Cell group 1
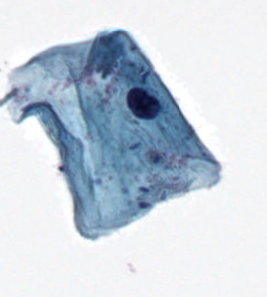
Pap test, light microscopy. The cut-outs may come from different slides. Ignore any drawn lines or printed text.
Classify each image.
Seen here: intermediate squamous cell(s) (category: normal cellular component).
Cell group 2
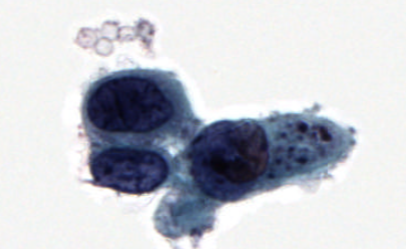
The finding here is high-grade squamous intraepithelial lesion (HSIL).
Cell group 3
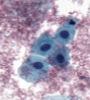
Interpretation: squamous metaplasia.
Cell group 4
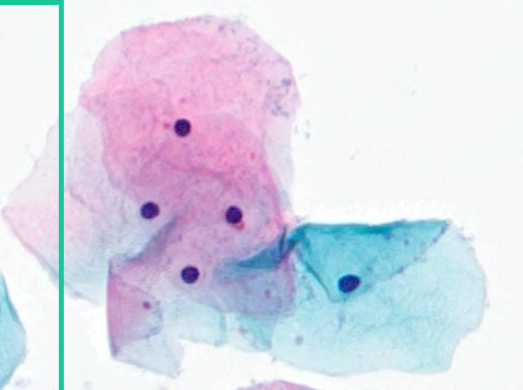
Interpretation: superficial squamous cell(s).
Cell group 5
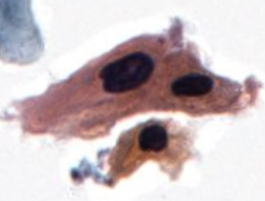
Squamous cell carcinoma. Category: epithelial cell abnormality, squamous.